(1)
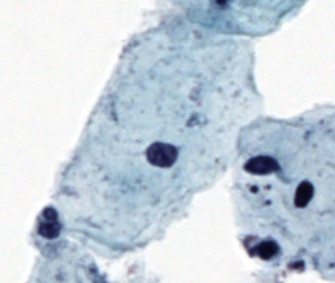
Cervical cytology, Papanicolaou stain.
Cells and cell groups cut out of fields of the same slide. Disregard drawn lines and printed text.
This shows intermediate squamous cell(s).
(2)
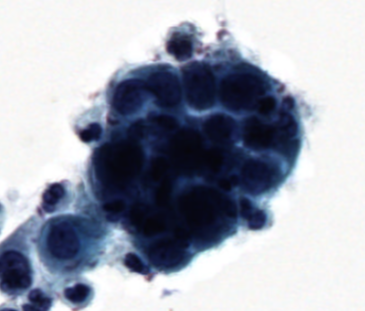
Interpretation: endocervical glandular cell(s).
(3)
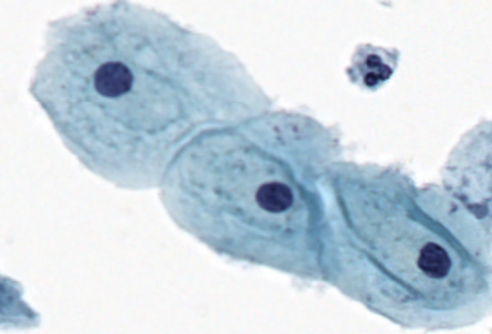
Interpretation: intermediate squamous cell(s).
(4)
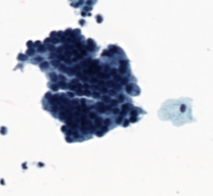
Seen here: endocervical glandular cell(s) (category: normal cellular component).